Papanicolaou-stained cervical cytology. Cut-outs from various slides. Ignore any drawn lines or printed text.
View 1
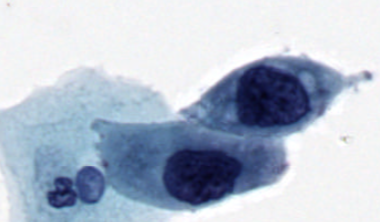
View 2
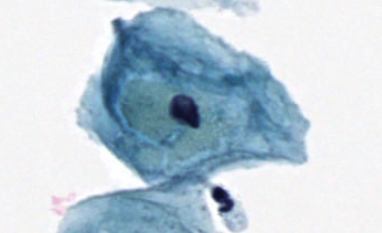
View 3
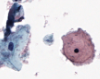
View 1: ASC-H
View 2: intermediate squamous cell(s)
View 3: Trichomonas vaginalis